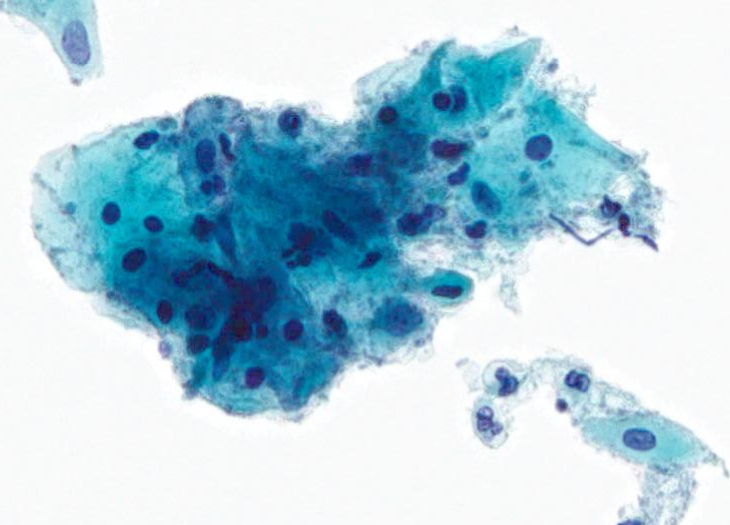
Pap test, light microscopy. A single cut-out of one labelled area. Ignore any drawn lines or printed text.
{"finding": "Gardnerella vaginalis", "category": "organism"}